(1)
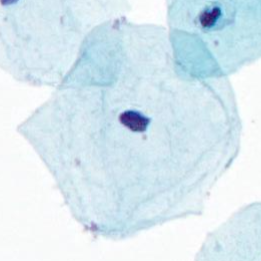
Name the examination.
Papanicolaou-stained cervical cytology.
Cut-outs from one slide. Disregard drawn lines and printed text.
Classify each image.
The finding here is intermediate squamous cell(s).
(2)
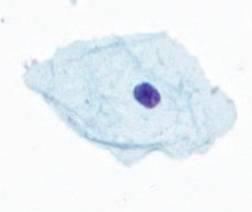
Read as intermediate squamous cell(s).
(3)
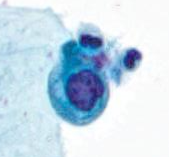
This shows high-grade squamous intraepithelial lesion (HSIL).
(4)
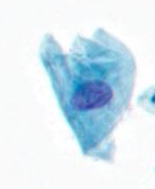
This shows atypical squamous cells of undetermined significance (ASC-US).
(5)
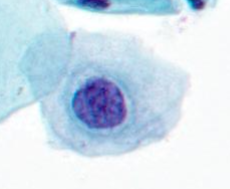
The finding here is atypical squamous cells of undetermined significance (ASC-US).